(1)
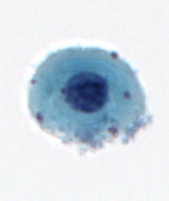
Cervical Pap test under the microscope.
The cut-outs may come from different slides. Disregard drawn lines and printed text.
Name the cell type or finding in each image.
Interpretation: parabasal cell(s).
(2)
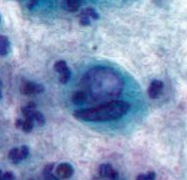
Interpretation: squamous cell carcinoma (SCC).
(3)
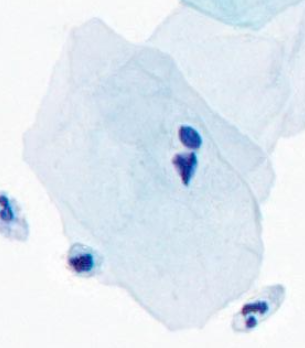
The finding here is superficial squamous cell(s).
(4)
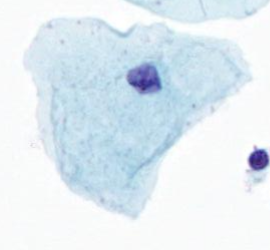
Seen here: intermediate squamous cell(s) (category: normal cellular component).
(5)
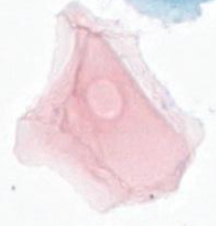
Read as superficial squamous cell(s).
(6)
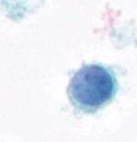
Atypical endocervical cells, NOS. Category: epithelial cell abnormality, glandular.
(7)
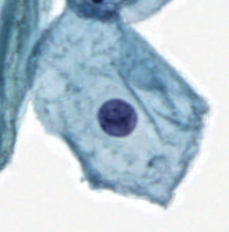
Intermediate squamous cell(s). Category: normal cellular component.
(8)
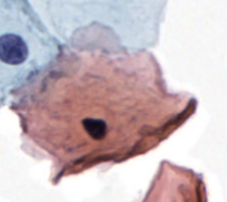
This shows superficial squamous cell(s).